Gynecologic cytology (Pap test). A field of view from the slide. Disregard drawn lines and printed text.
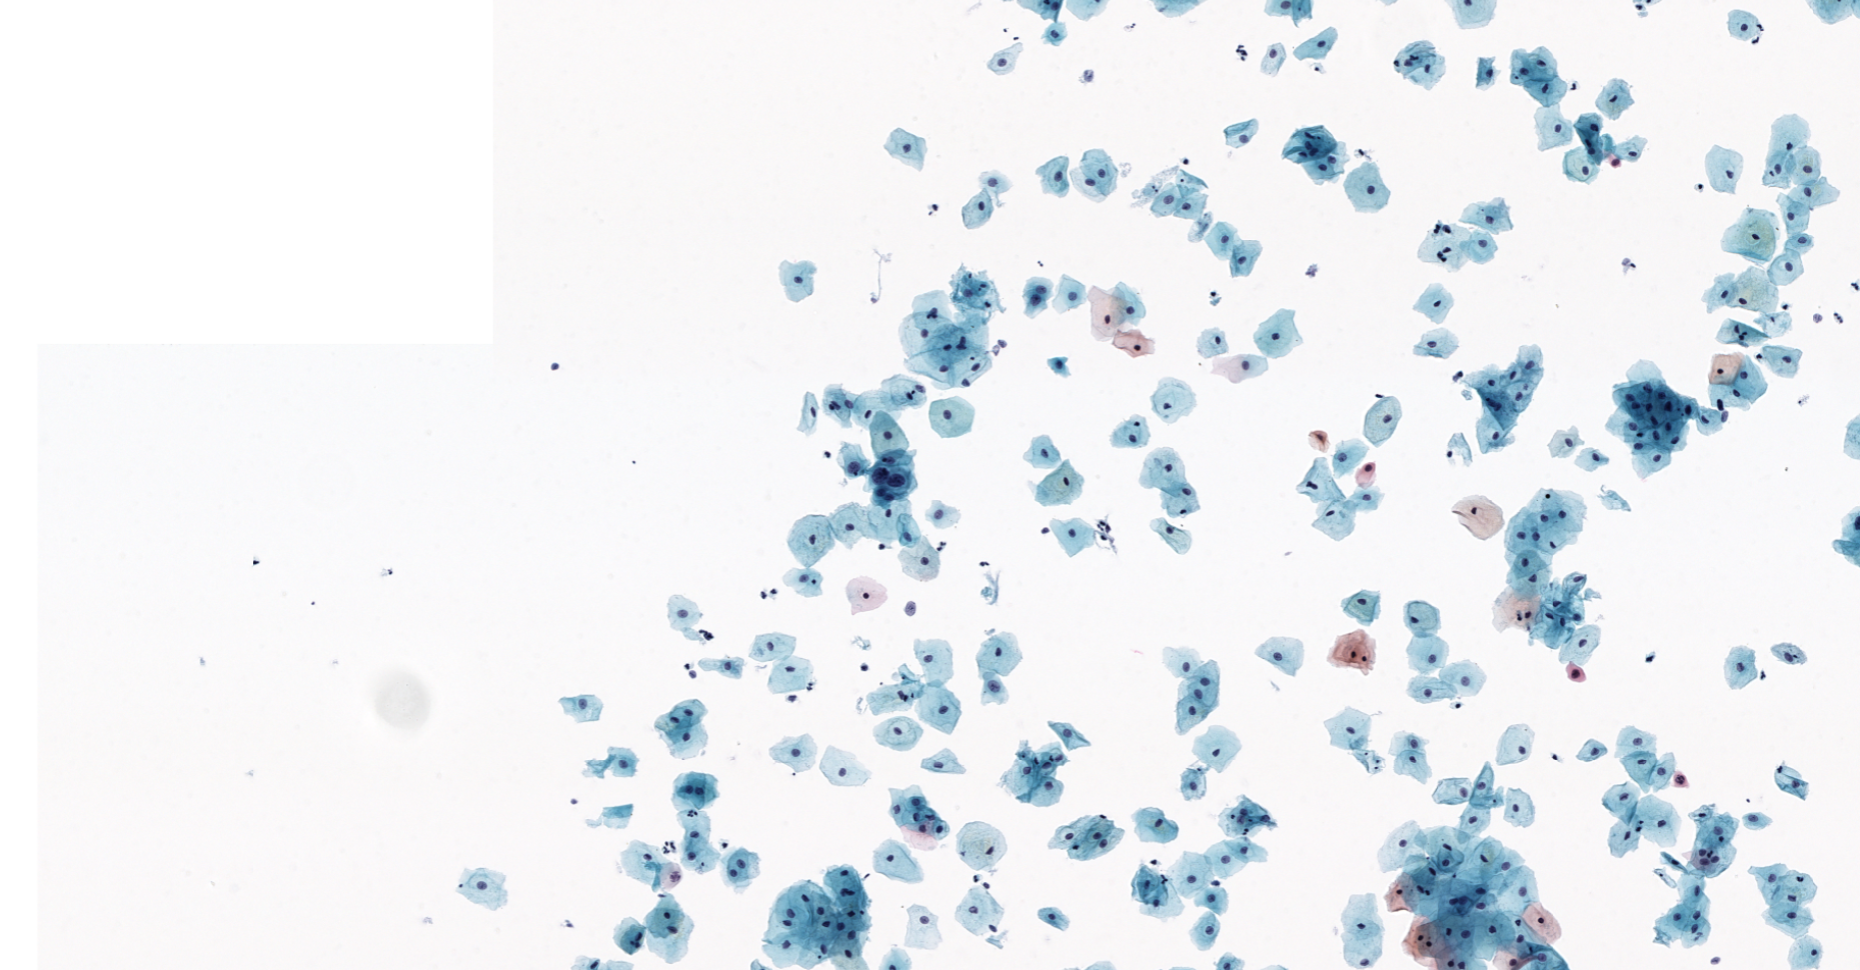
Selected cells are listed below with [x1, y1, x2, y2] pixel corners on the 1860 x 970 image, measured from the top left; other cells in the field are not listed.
LSIL at [817, 416, 968, 525]
Atypical squamous cells, cannot exclude HSIL (ASC-H) at [819, 442, 967, 514]